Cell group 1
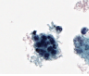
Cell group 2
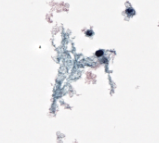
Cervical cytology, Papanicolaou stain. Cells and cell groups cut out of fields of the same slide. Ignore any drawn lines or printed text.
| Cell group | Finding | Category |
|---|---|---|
| 1 | atypical glandular cells, NOS | epithelial cell abnormality, glandular |
| 2 | fungal organisms morphologically consistent with Candida spp. | organism |